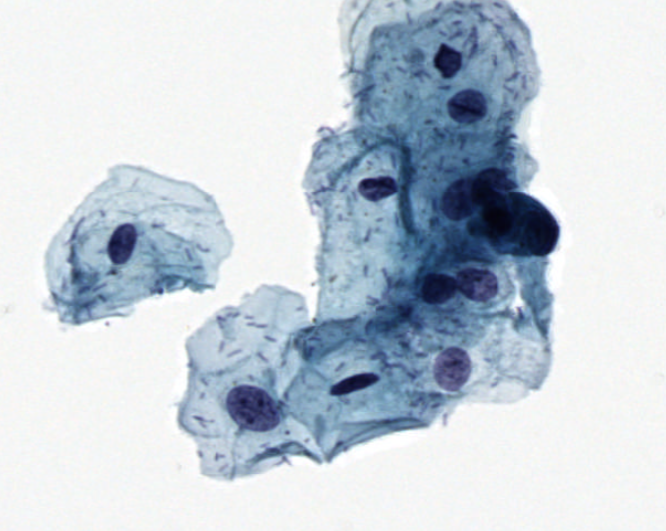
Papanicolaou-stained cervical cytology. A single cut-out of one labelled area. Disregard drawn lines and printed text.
{"finding": "intermediate squamous cell(s)", "category": "normal cellular component"}